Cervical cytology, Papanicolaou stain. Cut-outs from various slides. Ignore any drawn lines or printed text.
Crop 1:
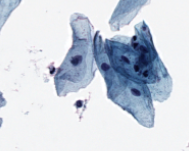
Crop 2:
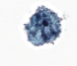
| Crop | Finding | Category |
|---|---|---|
| 1 | intermediate squamous cell(s) | normal cellular component |
| 2 | shift in flora suggestive of bacterial vaginosis | organism |